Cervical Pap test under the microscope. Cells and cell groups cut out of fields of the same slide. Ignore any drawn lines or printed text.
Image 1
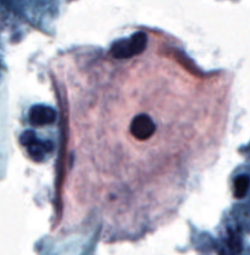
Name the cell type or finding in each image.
Superficial squamous cell(s).
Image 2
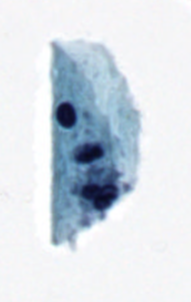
Interpretation: superficial squamous cell(s).
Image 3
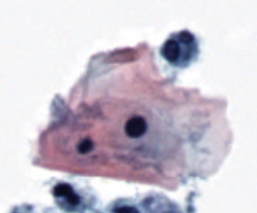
Seen here: superficial squamous cell(s) (category: normal cellular component).
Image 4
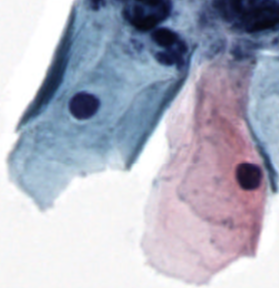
Superficial squamous cell(s).
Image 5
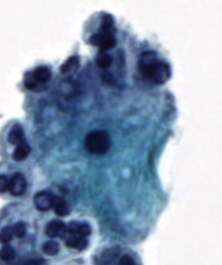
Seen here: superficial squamous cell(s) (category: normal cellular component).
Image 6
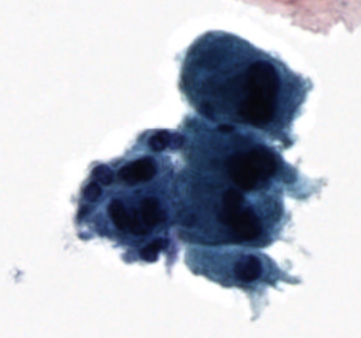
Interpretation: endocervical cell(s).
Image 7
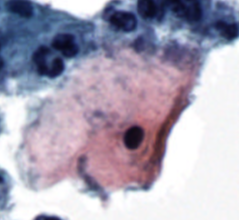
The finding here is superficial squamous cell(s).
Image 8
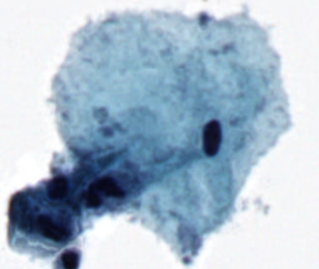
The finding here is Gardnerella vaginalis.